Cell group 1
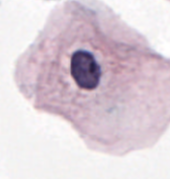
Pap test, light microscopy.
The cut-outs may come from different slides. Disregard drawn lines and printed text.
Finding: intermediate squamous cell(s)
Category: normal cellular component
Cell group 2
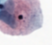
Finding: superficial squamous cell(s)
Category: normal cellular component
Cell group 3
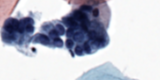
Finding: endocervical glandular cell(s)
Category: normal cellular component
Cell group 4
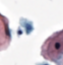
Finding: Trichomonas vaginalis
Category: organism
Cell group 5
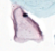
Finding: superficial squamous cell(s)
Category: normal cellular component